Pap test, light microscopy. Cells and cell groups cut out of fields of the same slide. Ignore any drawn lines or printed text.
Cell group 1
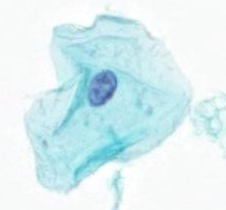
The finding here is intermediate squamous cell(s).
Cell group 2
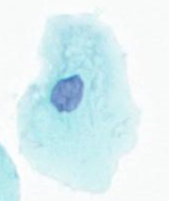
The finding here is intermediate squamous cell(s).
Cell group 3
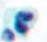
This shows polymorphonuclear neutrophil(s).
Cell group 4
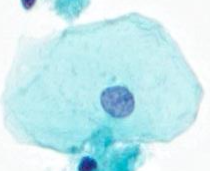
The finding here is intermediate squamous cell(s).
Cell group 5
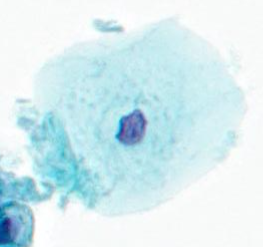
Intermediate squamous cell(s).
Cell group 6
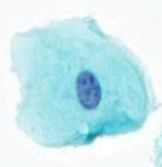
Read as intermediate squamous cell(s).
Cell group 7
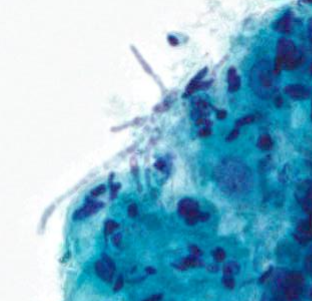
Candida spp. Category: organism.
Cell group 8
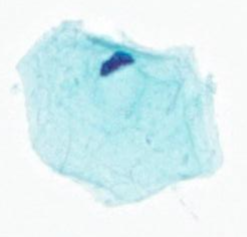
Superficial squamous cell(s).